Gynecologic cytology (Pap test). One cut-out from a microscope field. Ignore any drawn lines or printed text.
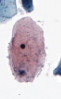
Interpretation: superficial squamous cell(s).